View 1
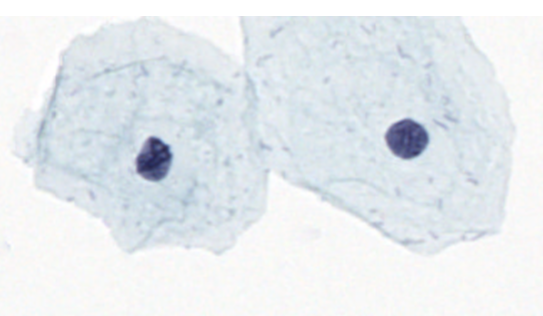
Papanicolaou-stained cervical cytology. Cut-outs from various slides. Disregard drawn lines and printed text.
Finding: intermediate squamous cell(s)
Category: normal cellular component
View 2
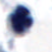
Finding: neutrophil(s)